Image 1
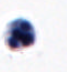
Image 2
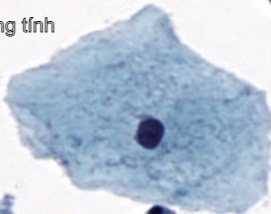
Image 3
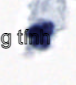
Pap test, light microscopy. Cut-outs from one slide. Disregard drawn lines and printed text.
{"image_1": "neutrophil(s)", "image_2": "intermediate squamous cell(s)", "image_3": "neutrophil(s)"}